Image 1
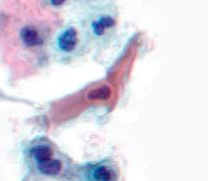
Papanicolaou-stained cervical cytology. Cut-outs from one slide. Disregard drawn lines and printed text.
{"finding": "ASC-H", "category": "epithelial cell abnormality, squamous"}
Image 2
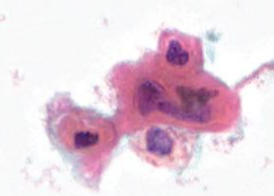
{"finding": "squamous cell carcinoma", "category": "epithelial cell abnormality, squamous"}
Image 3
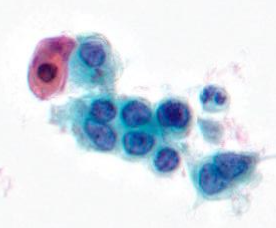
{"finding": "HSIL", "category": "epithelial cell abnormality, squamous"}